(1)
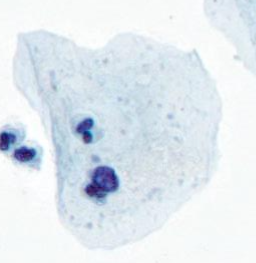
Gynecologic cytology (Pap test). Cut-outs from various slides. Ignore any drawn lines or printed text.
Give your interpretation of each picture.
Seen here: superficial squamous cell(s) (category: normal cellular component).
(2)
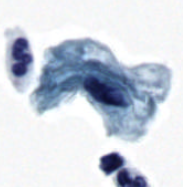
This shows intermediate squamous cell(s).
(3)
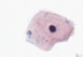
Superficial squamous cell(s). Category: normal cellular component.
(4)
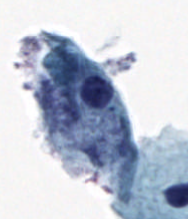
Seen here: shift in flora suggestive of bacterial vaginosis (category: organism).